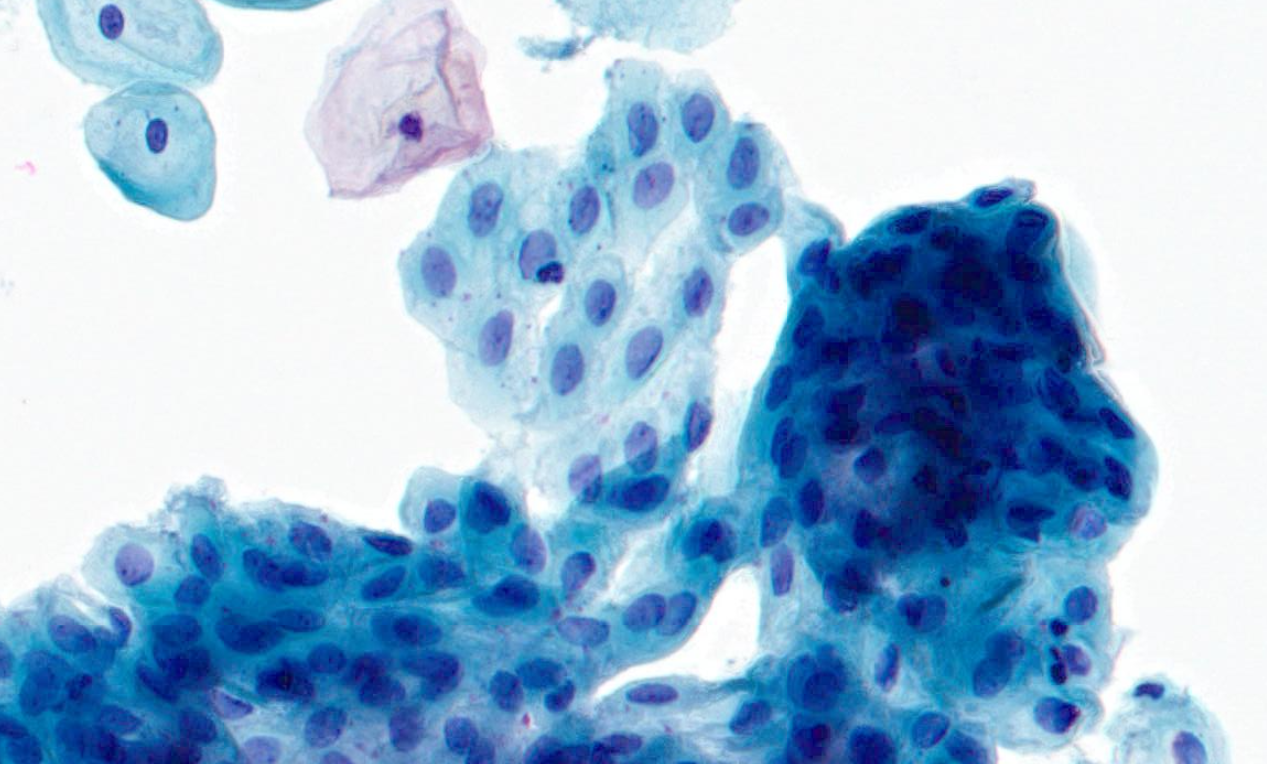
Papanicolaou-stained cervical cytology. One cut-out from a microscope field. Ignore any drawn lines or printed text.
{"finding": "squamous metaplasia", "category": "non-neoplastic finding"}